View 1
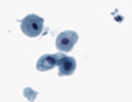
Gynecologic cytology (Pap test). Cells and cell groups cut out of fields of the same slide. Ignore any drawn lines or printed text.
This shows squamous metaplasia.
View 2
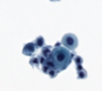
The finding here is squamous metaplasia.
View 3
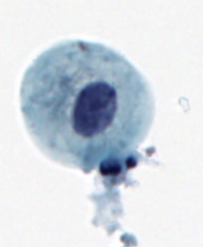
Seen here: squamous metaplasia (category: non-neoplastic finding).
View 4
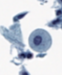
Interpretation: squamous metaplasia.
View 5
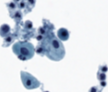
Read as squamous metaplasia.
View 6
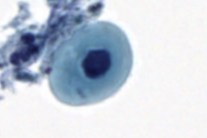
This shows squamous metaplasia.